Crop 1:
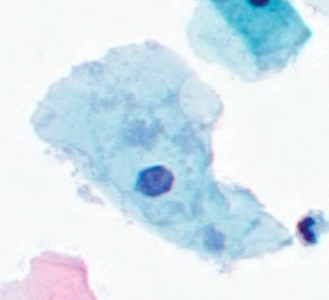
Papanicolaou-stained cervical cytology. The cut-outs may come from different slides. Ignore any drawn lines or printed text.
The finding here is intermediate squamous cell(s).
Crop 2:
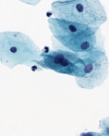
Seen here: intermediate squamous cell(s) (category: normal cellular component).
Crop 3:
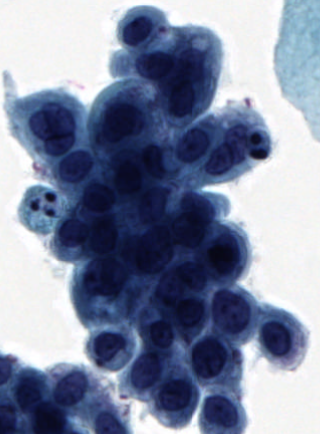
High-grade squamous intraepithelial lesion (HSIL).